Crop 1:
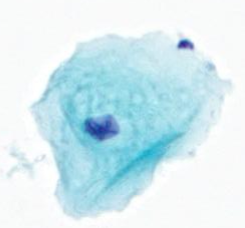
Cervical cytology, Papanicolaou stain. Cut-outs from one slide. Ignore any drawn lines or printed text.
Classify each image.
The finding here is intermediate squamous cell(s).
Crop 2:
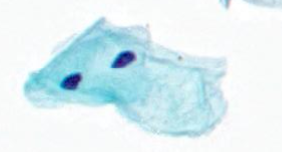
Read as intermediate squamous cell(s).
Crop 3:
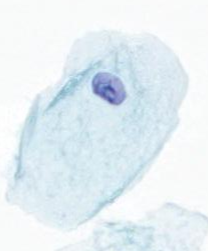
Read as intermediate squamous cell(s).